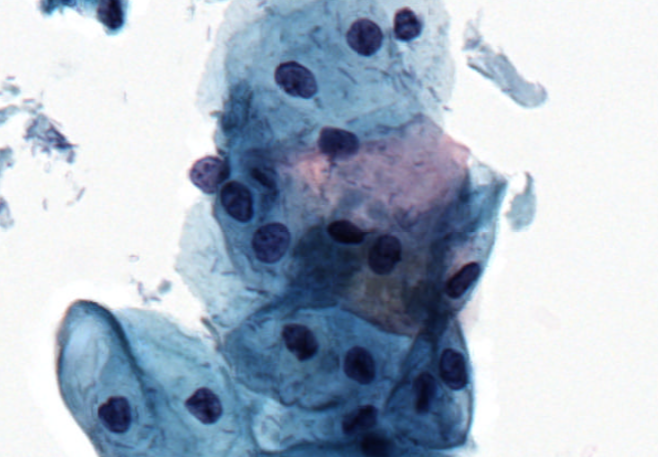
Cervical cytology, Papanicolaou stain.
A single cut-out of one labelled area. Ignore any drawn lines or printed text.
Read as intermediate squamous cell(s).